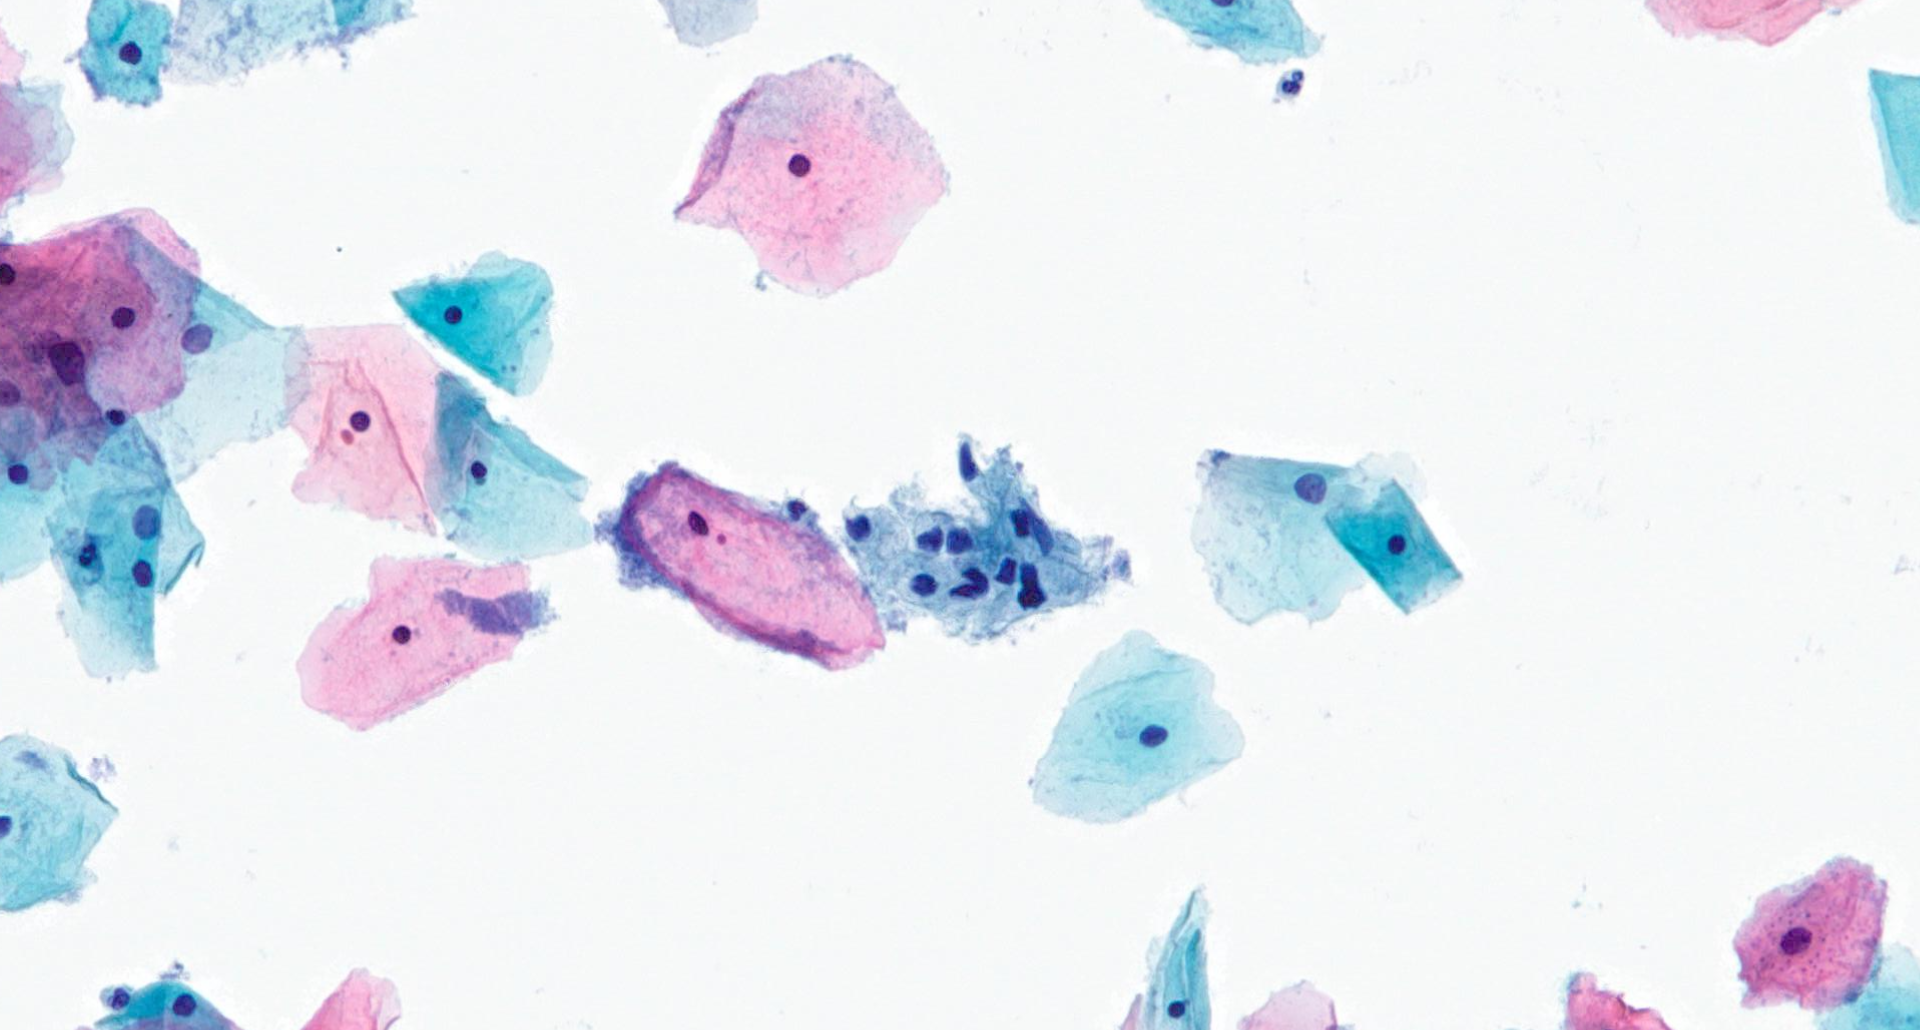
Gynecologic cytology (Pap test).
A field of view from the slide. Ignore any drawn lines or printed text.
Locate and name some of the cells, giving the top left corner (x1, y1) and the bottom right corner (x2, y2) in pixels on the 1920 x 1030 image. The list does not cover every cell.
1. Intermediate squamous cell(s): x1=4, y1=214, x2=318, y2=694
2. Superficial squamous cell(s): x1=602, y1=439, x2=916, y2=692
3. Superficial squamous cell(s): x1=643, y1=29, x2=974, y2=318
4. Intermediate squamous cell(s): x1=1024, y1=611, x2=1247, y2=834
5. Intermediate squamous cell(s): x1=1180, y1=424, x2=1403, y2=627
6. Superficial squamous cell(s): x1=1721, y1=827, x2=1888, y2=1028